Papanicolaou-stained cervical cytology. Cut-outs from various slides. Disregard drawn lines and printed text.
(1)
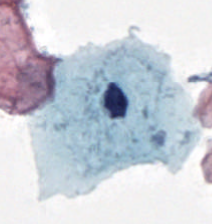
Interpretation: intermediate squamous cell(s).
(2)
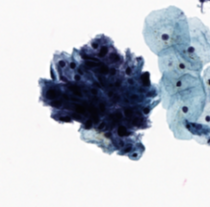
The finding here is low-grade squamous intraepithelial lesion (LSIL).
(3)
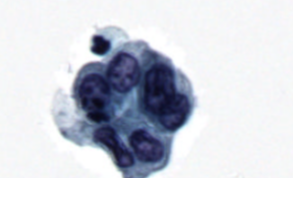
HSIL.
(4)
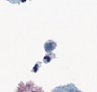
The finding here is Trichomonas vaginalis.
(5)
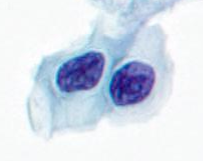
This shows low-grade squamous intraepithelial lesion (LSIL).
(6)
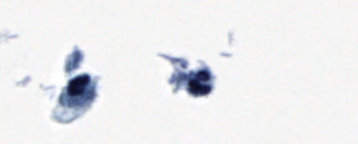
This shows polymorphonuclear neutrophil(s).